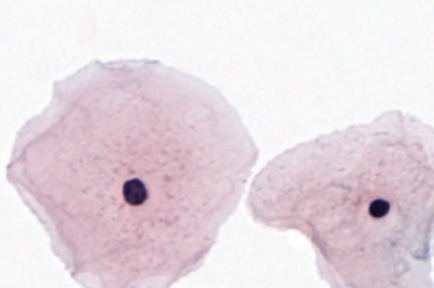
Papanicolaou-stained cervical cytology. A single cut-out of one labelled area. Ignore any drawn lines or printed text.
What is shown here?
Interpretation: superficial squamous cell(s).